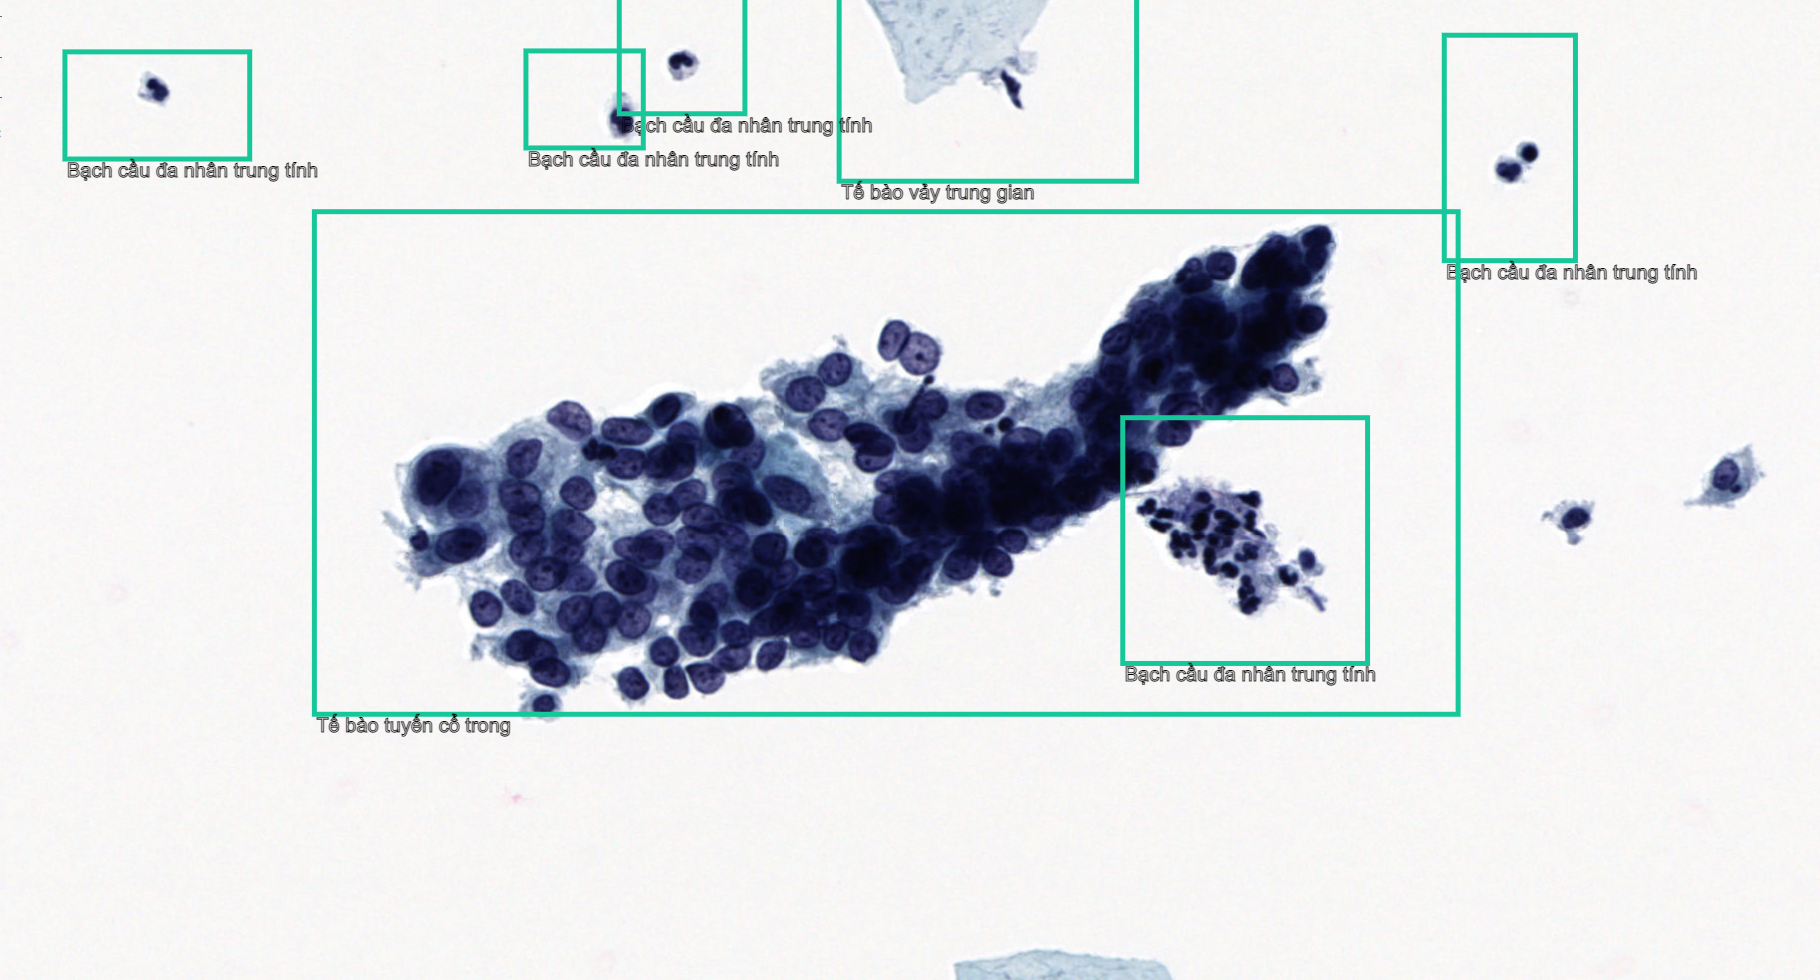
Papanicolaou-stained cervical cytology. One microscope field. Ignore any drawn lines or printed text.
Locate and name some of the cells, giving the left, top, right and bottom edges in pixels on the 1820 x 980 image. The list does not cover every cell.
1. Polymorphonuclear neutrophil(s): left=65, top=52, right=250, bottom=159
2. Polymorphonuclear neutrophil(s): left=526, top=51, right=643, bottom=148